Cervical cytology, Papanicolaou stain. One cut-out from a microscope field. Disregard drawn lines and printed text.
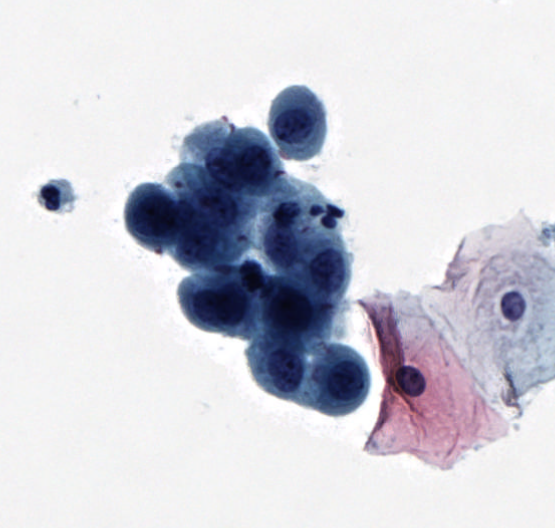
Finding: basal cell(s)
Category: normal cellular component